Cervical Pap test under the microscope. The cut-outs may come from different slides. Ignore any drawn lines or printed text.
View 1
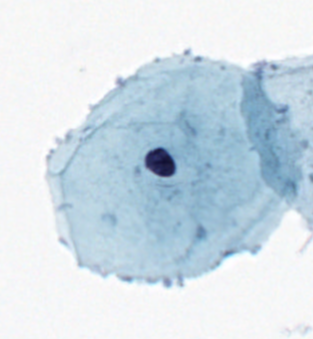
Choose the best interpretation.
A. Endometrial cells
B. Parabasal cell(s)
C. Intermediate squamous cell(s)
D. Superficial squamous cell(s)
C. Intermediate squamous cell(s)
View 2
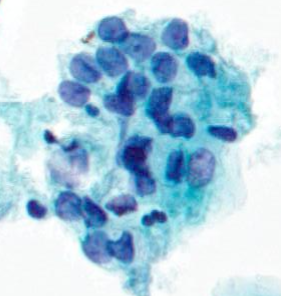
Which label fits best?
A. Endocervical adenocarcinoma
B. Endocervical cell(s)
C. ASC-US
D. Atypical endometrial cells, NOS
B. Endocervical cell(s)